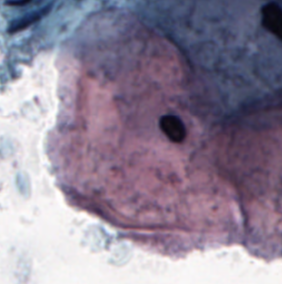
Cervical cytology, Papanicolaou stain.
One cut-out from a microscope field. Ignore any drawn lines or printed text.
Finding: superficial squamous cell(s)
Category: normal cellular component